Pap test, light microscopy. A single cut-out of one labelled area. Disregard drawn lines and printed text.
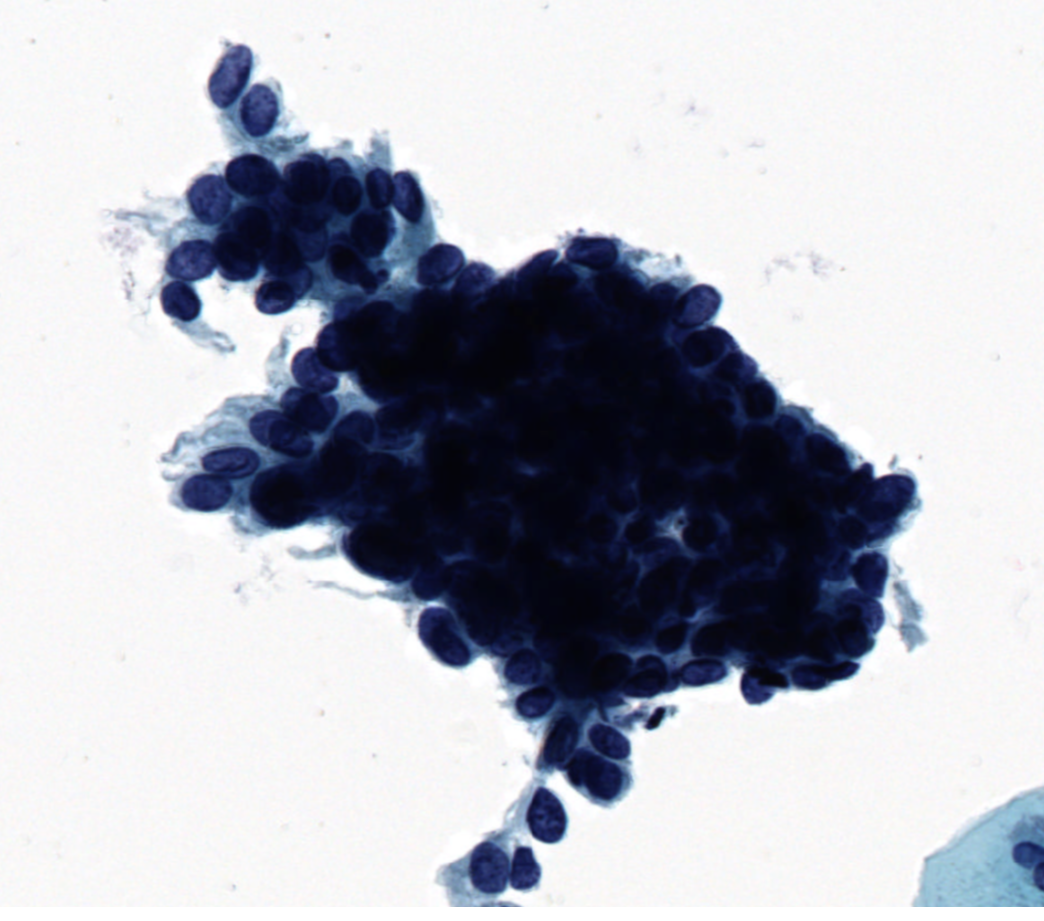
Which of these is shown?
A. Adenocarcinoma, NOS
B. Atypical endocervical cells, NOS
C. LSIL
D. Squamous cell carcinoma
B. Atypical endocervical cells, NOS